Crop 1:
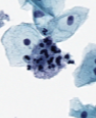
Cervical cytology, Papanicolaou stain.
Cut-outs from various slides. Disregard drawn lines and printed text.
{"finding": "neutrophil(s)"}
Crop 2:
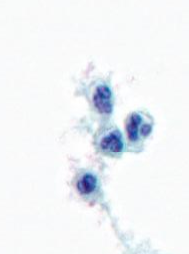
{"finding": "neutrophil(s)"}
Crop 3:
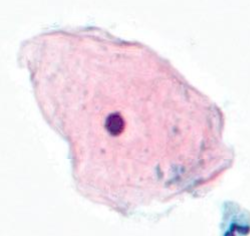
{"finding": "superficial squamous cell(s)", "category": "normal cellular component"}
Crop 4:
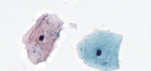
{"finding": "superficial squamous cell(s)", "category": "normal cellular component"}
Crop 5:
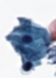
{"finding": "squamous metaplasia", "category": "non-neoplastic finding"}
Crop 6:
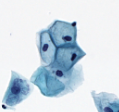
{"finding": "intermediate squamous cell(s)", "category": "normal cellular component"}
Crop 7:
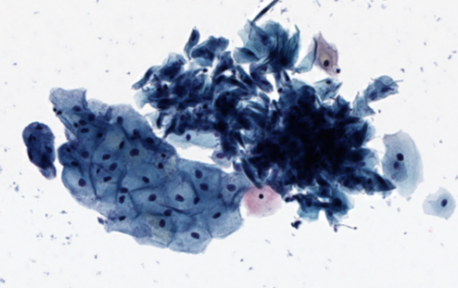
{"finding": "Candida spp.", "category": "organism"}
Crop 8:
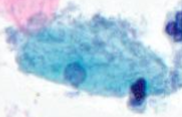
{"finding": "Gardnerella vaginalis", "category": "organism"}